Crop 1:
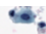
Papanicolaou-stained cervical cytology.
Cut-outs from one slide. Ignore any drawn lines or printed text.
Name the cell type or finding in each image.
This shows basal cell(s).
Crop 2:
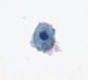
Read as parabasal cell(s).
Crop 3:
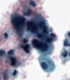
Parabasal cell(s).
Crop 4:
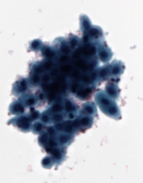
This shows parabasal cell(s).